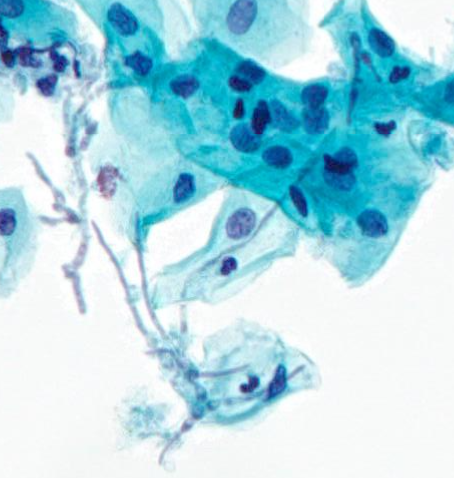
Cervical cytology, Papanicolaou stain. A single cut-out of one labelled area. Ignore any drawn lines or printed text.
Interpretation: fungal organisms morphologically consistent with Candida spp.